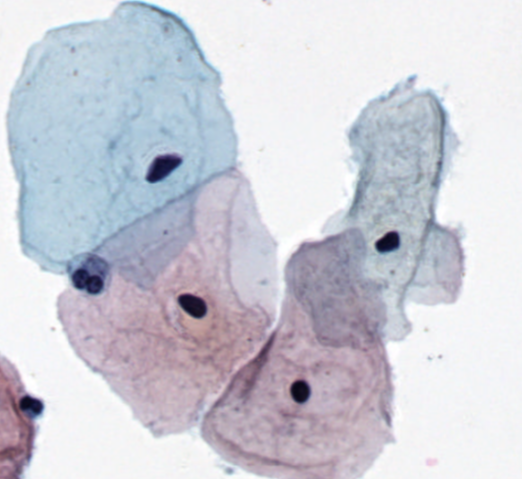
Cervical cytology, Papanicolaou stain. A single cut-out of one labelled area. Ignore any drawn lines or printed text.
Read as superficial squamous cell(s).